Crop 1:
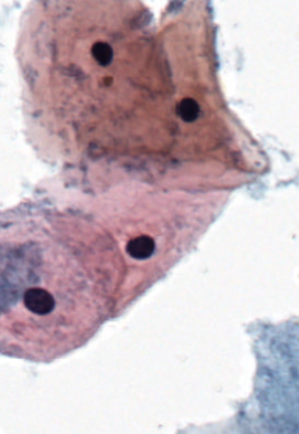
Pap test, light microscopy.
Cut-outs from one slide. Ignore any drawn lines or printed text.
Finding: superficial squamous cell(s)
Category: normal cellular component
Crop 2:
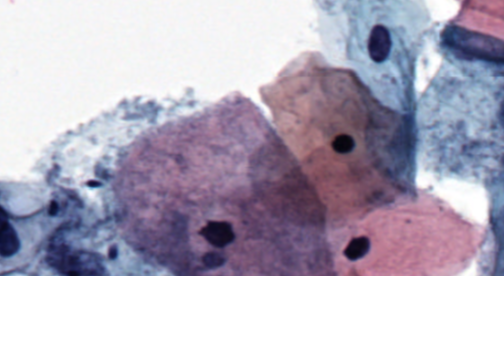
Finding: Gardnerella vaginalis
Category: organism
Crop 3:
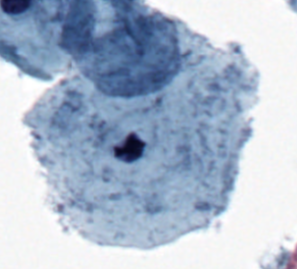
Finding: Gardnerella vaginalis
Category: organism
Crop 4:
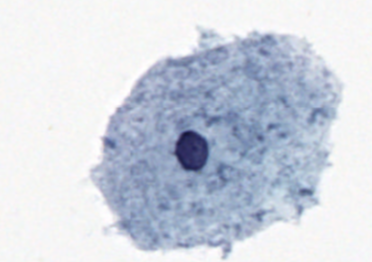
Finding: superficial squamous cell(s)
Category: normal cellular component
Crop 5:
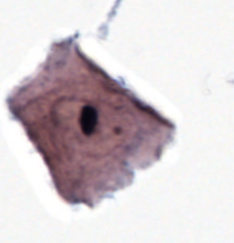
Finding: superficial squamous cell(s)
Category: normal cellular component
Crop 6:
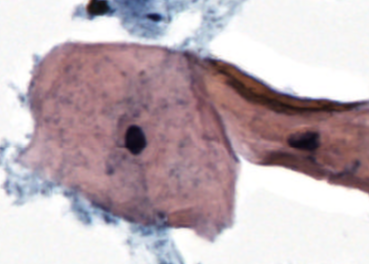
Finding: Gardnerella vaginalis
Category: organism